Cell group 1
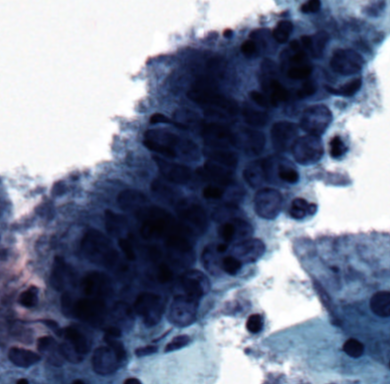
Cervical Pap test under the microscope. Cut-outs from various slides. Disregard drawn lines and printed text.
The finding here is endocervical glandular cell(s).
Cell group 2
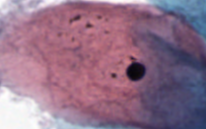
This shows superficial squamous cell(s).
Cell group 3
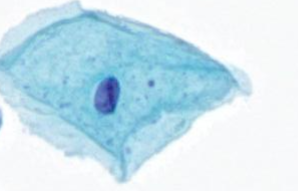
Seen here: intermediate squamous cell(s) (category: normal cellular component).
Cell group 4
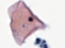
Superficial squamous cell(s).
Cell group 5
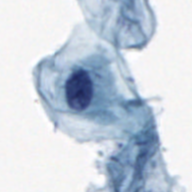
The finding here is parabasal cell(s).